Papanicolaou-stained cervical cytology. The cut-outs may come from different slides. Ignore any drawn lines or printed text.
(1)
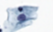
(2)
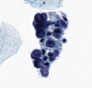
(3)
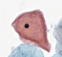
Image 1: atypical squamous cells of undetermined significance (ASC-US)
Image 2: HSIL
Image 3: superficial squamous cell(s)